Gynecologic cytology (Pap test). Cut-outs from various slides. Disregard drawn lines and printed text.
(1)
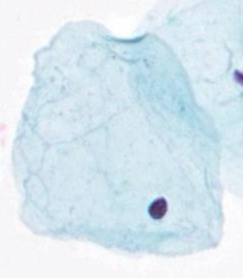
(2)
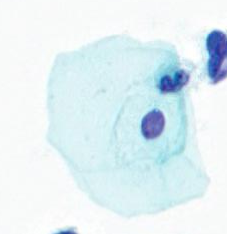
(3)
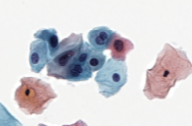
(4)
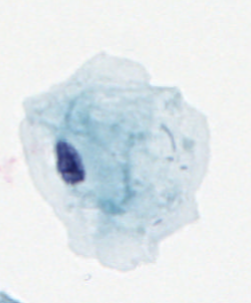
Image 1: superficial squamous cell(s)
Image 2: superficial squamous cell(s)
Image 3: ASC-US
Image 4: intermediate squamous cell(s)